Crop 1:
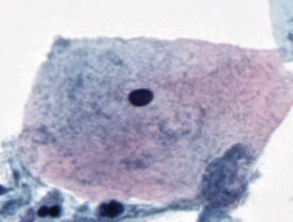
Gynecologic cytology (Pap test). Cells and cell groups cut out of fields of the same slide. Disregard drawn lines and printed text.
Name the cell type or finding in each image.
Superficial squamous cell(s).
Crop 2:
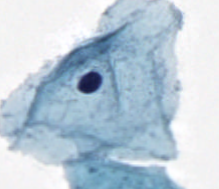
This shows superficial squamous cell(s).
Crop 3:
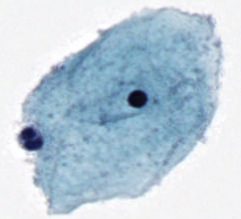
The finding here is superficial squamous cell(s).
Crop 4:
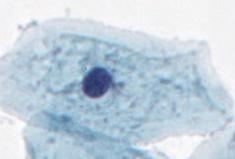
This shows intermediate squamous cell(s).
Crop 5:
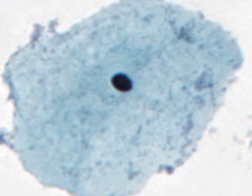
This shows superficial squamous cell(s).